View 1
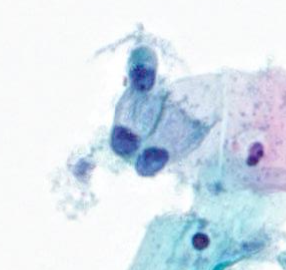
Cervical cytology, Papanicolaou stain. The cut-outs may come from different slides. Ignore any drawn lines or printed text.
This shows endocervical cell(s).
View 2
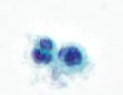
Read as polymorphonuclear neutrophil(s).
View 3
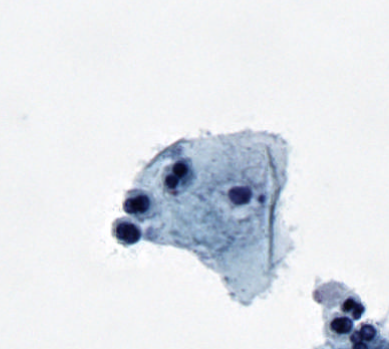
The finding here is squamous cell(s) with a perinuclear halo.
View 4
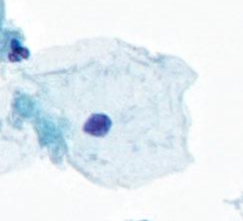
Read as intermediate squamous cell(s).
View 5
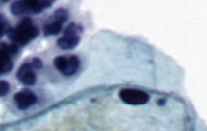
Superficial squamous cell(s). Category: normal cellular component.